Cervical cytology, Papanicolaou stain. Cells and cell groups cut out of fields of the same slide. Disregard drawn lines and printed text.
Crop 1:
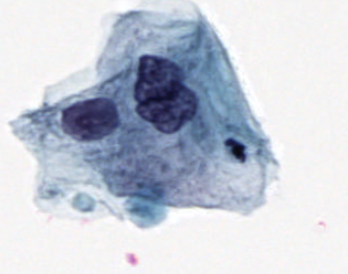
{"finding": "LSIL", "category": "epithelial cell abnormality, squamous"}
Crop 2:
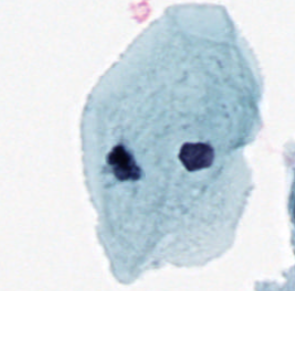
{"finding": "intermediate squamous cell(s)", "category": "normal cellular component"}
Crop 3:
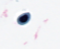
{"finding": "ASC-US", "category": "epithelial cell abnormality, squamous"}
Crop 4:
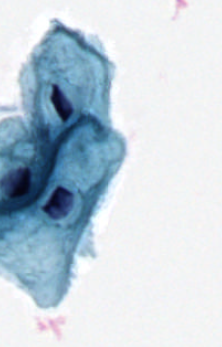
{"finding": "superficial squamous cell(s)", "category": "normal cellular component"}
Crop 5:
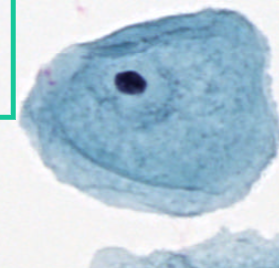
{"finding": "intermediate squamous cell(s)", "category": "normal cellular component"}